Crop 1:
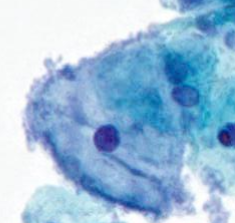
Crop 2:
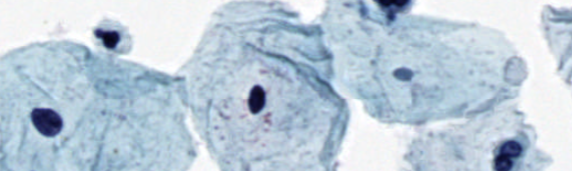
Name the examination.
Papanicolaou-stained cervical cytology.
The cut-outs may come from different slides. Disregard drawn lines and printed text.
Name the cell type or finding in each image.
Crop 1: Gardnerella vaginalis
Crop 2: superficial squamous cell(s)